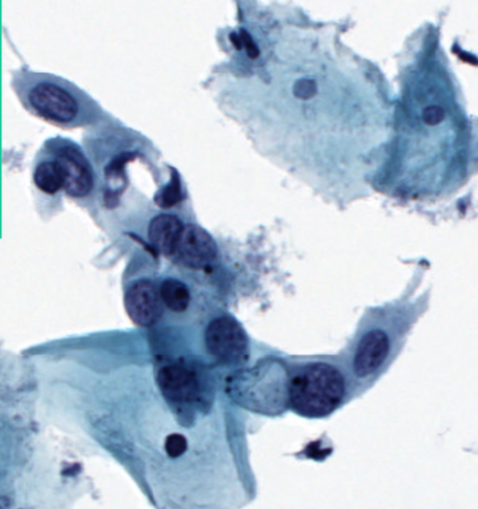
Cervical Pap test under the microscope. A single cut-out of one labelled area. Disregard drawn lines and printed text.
{"finding": "ASC-US", "category": "epithelial cell abnormality, squamous"}